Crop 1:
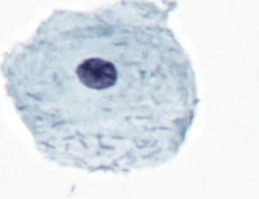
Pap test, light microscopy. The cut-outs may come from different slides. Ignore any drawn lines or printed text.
Intermediate squamous cell(s). Category: normal cellular component.
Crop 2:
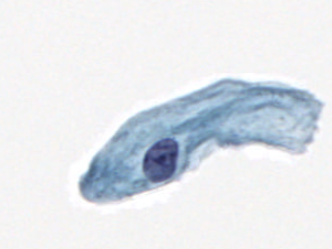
Intermediate squamous cell(s). Category: normal cellular component.
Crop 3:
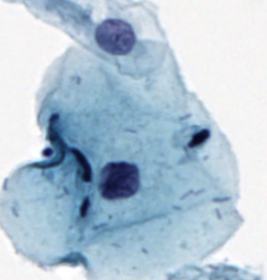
Intermediate squamous cell(s). Category: normal cellular component.
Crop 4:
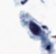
Atypical squamous cells, cannot exclude HSIL (ASC-H).
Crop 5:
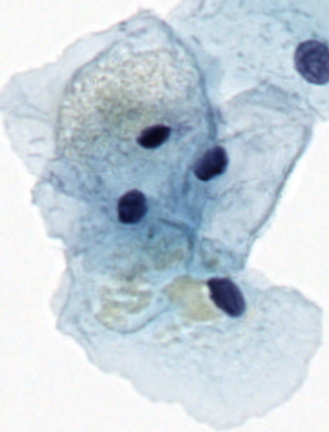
This shows superficial squamous cell(s).